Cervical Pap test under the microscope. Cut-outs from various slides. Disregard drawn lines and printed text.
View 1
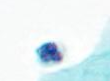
Finding: polymorphonuclear neutrophil(s)
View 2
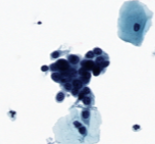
Finding: squamous metaplasia
Category: non-neoplastic finding
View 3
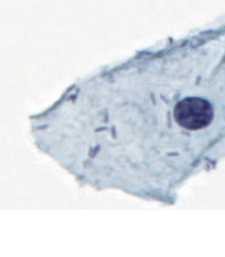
Finding: intermediate squamous cell(s)
Category: normal cellular component
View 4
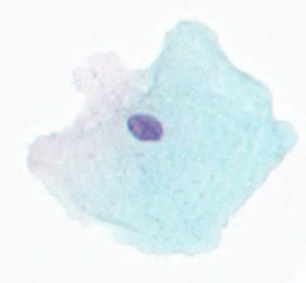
Finding: superficial squamous cell(s)
Category: normal cellular component
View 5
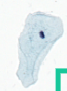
Finding: intermediate squamous cell(s)
Category: normal cellular component
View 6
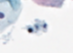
Finding: Trichomonas vaginalis
Category: organism
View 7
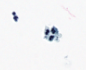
Finding: polymorphonuclear neutrophil(s)
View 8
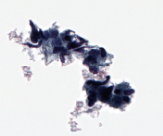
Finding: high-grade squamous intraepithelial lesion (HSIL)
Category: epithelial cell abnormality, squamous